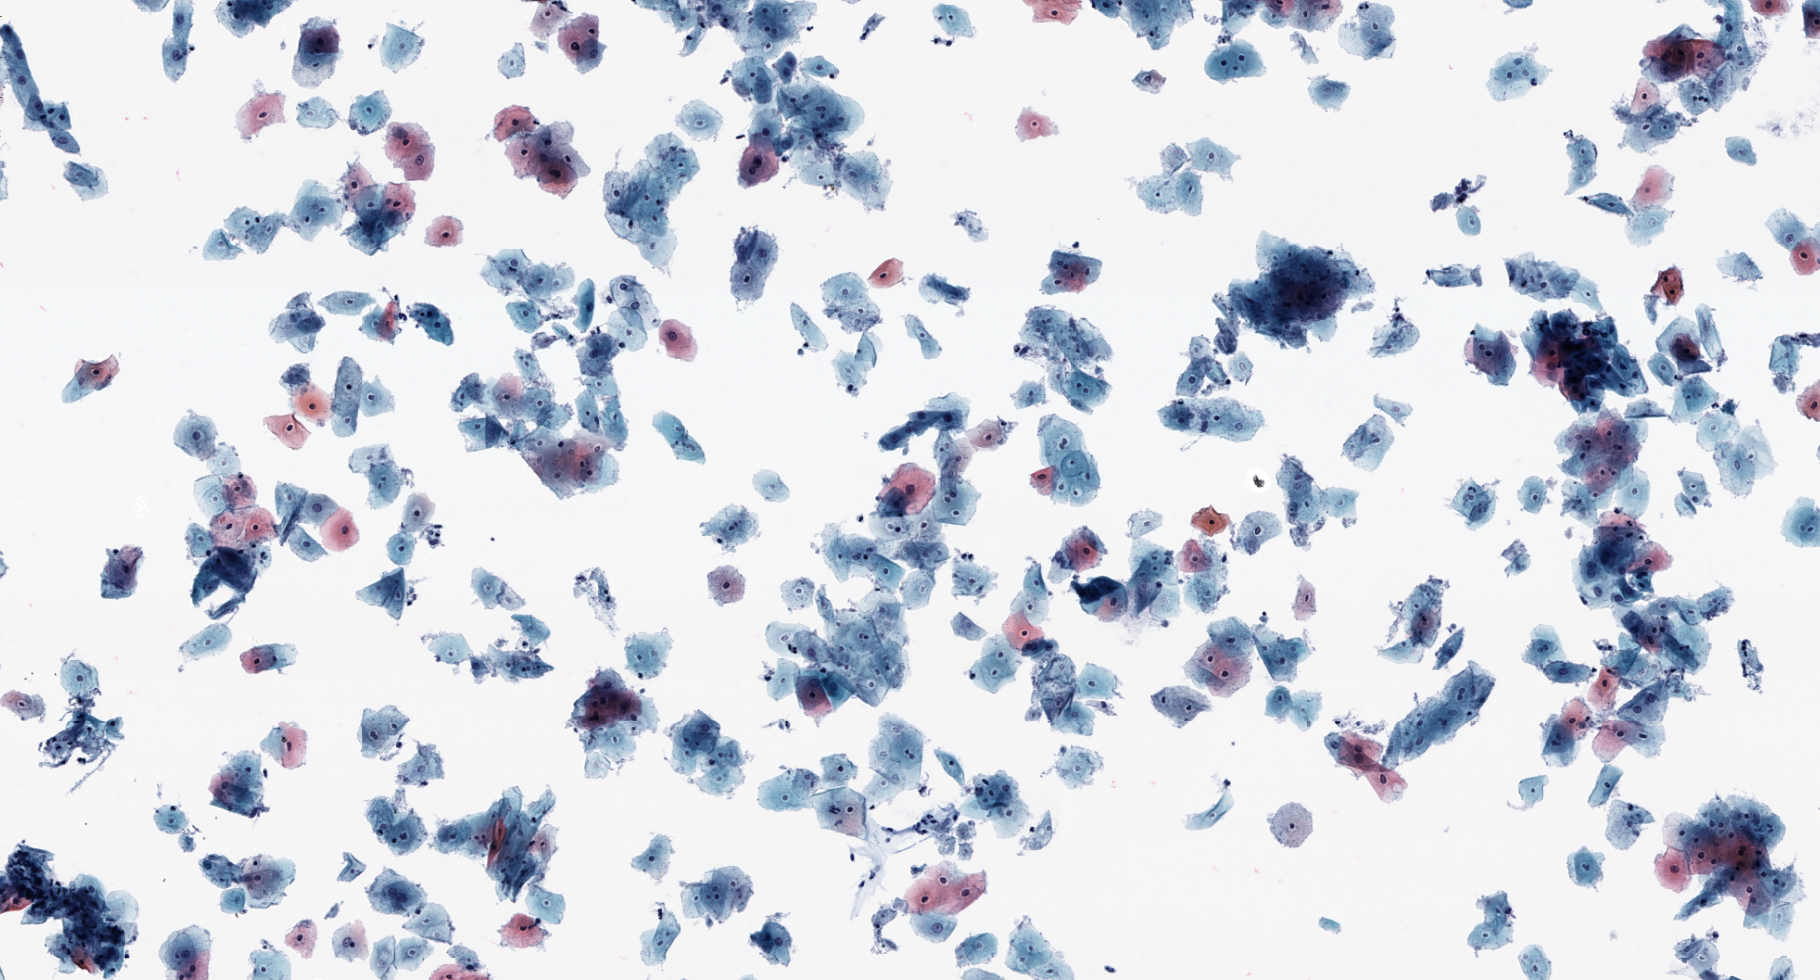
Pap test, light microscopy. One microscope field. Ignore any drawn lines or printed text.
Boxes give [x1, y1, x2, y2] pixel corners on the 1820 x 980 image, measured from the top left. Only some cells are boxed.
Squamous cell(s) with a perinuclear halo at [446, 554, 525, 625]
Squamous cell(s) with a perinuclear halo at [865, 294, 982, 382]
Superficial squamous cell(s) at [1012, 416, 1131, 511]